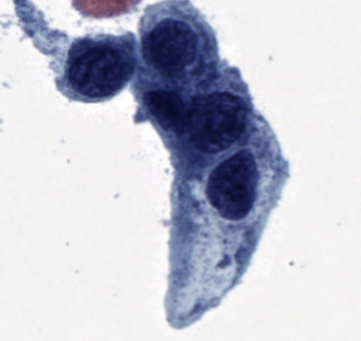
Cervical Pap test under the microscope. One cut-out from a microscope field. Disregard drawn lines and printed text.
ASC-H. Category: epithelial cell abnormality, squamous.